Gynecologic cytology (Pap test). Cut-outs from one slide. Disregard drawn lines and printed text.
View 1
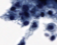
This shows polymorphonuclear neutrophil(s).
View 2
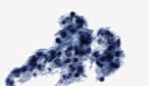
Polymorphonuclear neutrophil(s).